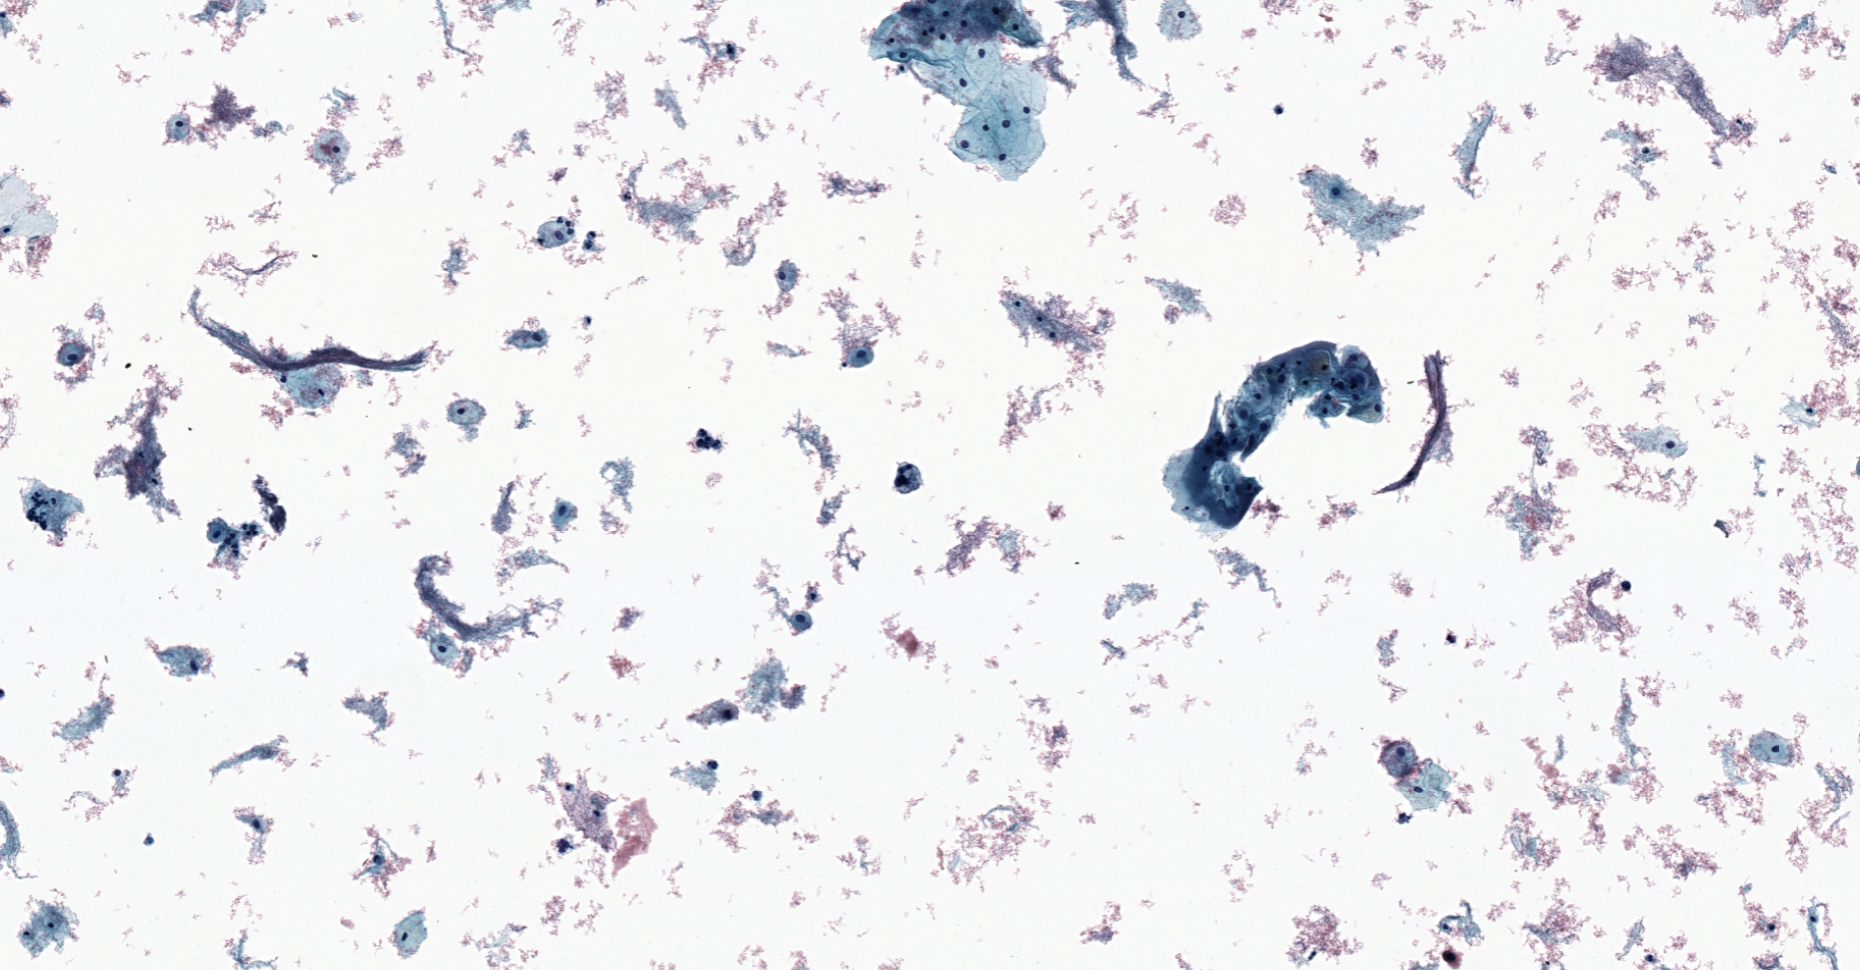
Gynecologic cytology (Pap test).
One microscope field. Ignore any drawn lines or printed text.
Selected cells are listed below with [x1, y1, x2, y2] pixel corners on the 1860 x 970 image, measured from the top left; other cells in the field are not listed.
1. Parabasal cell(s): [52, 331, 106, 374]
2. Squamous metaplasia: [204, 505, 268, 557]
3. Squamous metaplasia: [540, 485, 589, 539]
4. Squamous metaplasia: [838, 338, 887, 383]